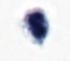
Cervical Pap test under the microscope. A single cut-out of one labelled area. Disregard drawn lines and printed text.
The finding here is neutrophil(s).